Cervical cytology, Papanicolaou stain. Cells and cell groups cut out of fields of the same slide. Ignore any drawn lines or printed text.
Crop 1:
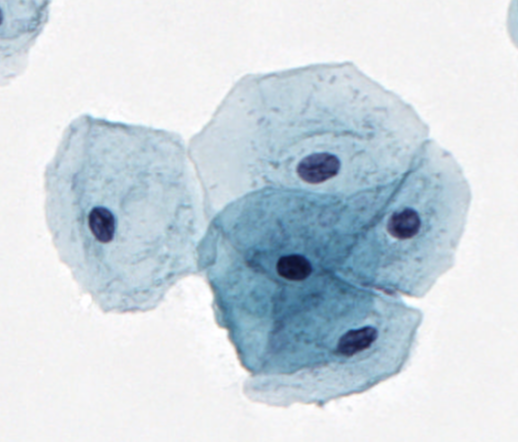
Finding: intermediate squamous cell(s)
Category: normal cellular component
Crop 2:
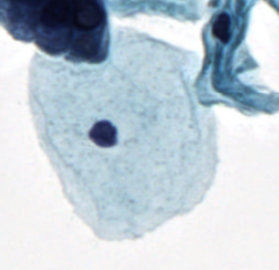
Finding: superficial squamous cell(s)
Category: normal cellular component
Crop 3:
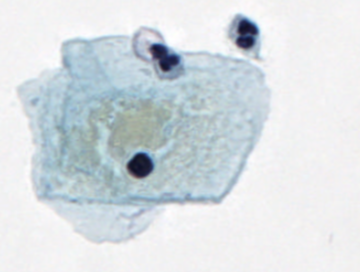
Finding: superficial squamous cell(s)
Category: normal cellular component